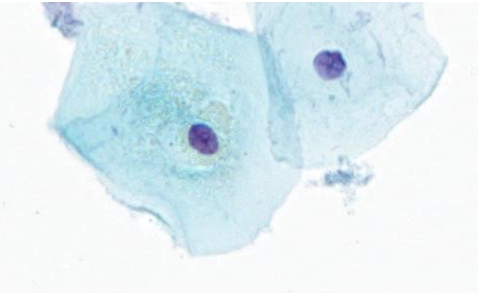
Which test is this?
Pap test, light microscopy.
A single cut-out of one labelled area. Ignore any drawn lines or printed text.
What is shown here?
The finding here is intermediate squamous cell(s).